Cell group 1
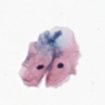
Cervical cytology, Papanicolaou stain.
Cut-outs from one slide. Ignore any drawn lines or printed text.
Interpretation: superficial squamous cell(s).
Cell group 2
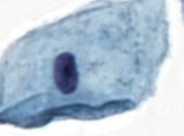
Seen here: intermediate squamous cell(s) (category: normal cellular component).
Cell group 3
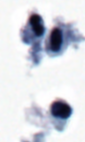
Read as polymorphonuclear neutrophil(s).
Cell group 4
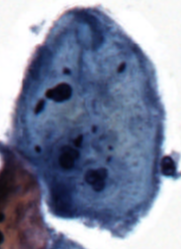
Read as superficial squamous cell(s).
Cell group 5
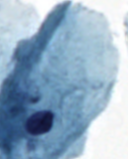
Seen here: superficial squamous cell(s) (category: normal cellular component).